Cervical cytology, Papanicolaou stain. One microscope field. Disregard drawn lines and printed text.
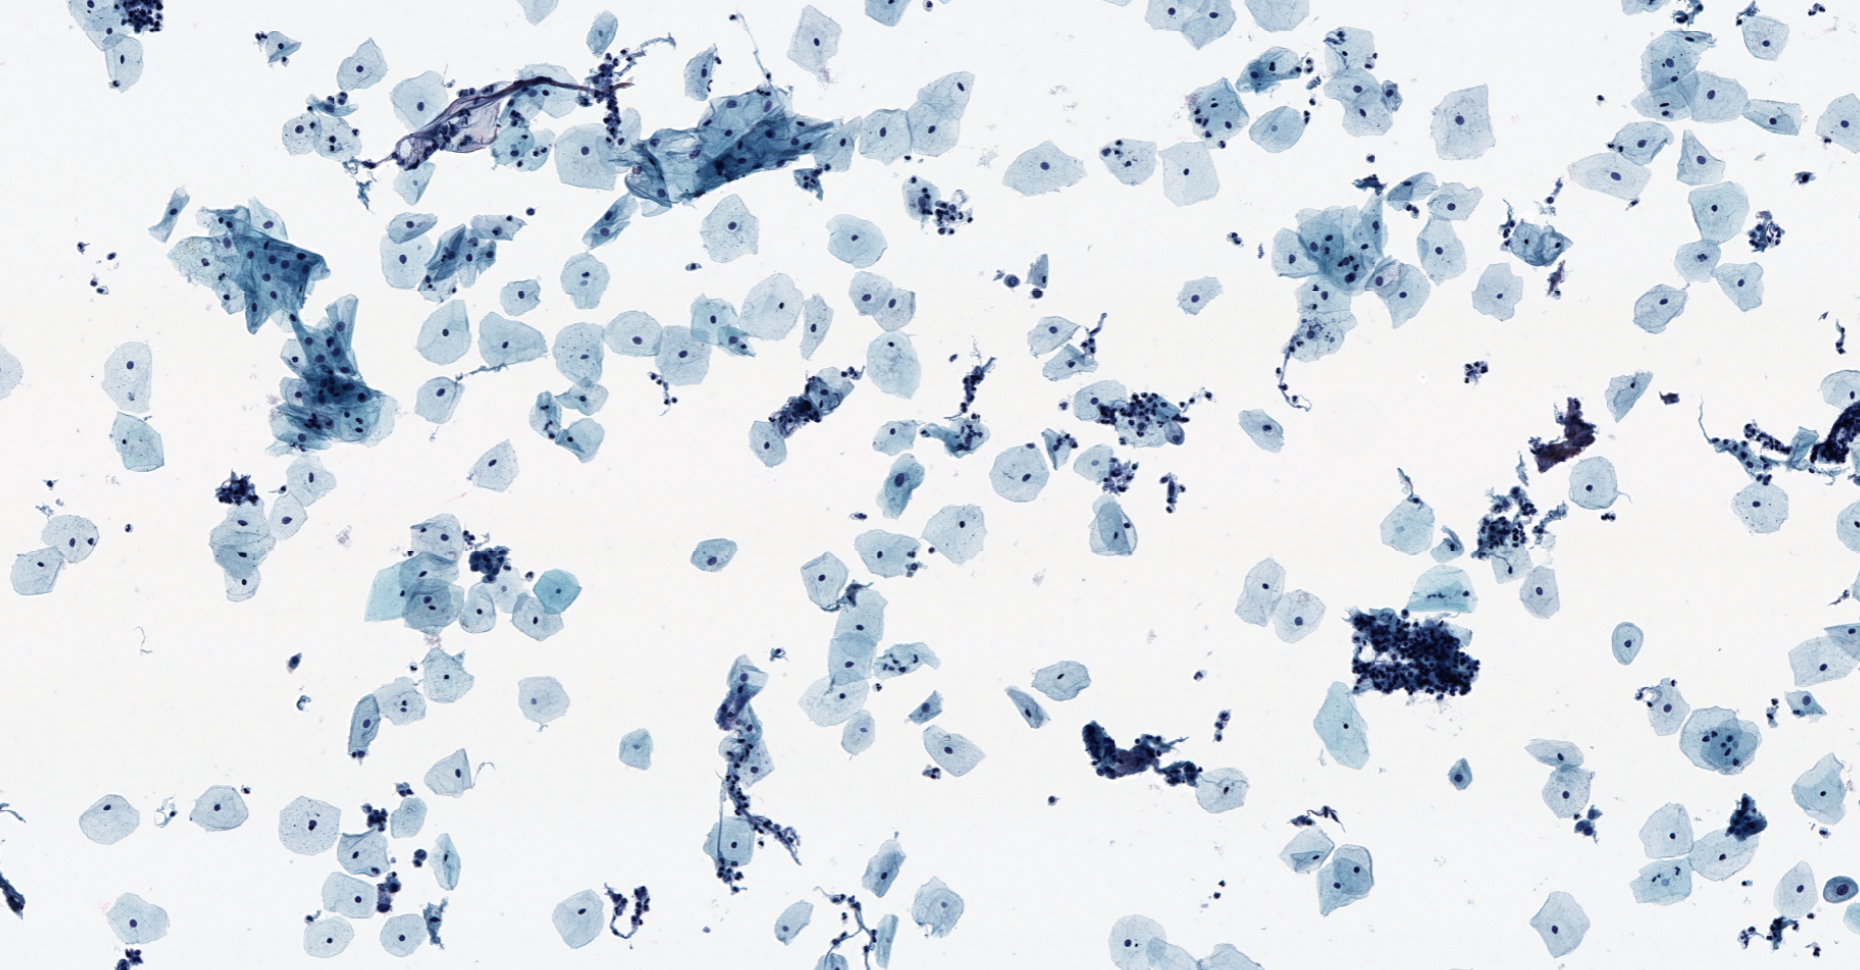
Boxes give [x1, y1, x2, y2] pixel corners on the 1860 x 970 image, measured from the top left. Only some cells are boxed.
Squamous metaplasia at [272, 642, 326, 688]
Neutrophil(s) at [919, 760, 954, 794]
Neutrophil(s) at [925, 192, 983, 258]
Neutrophil(s) at [1437, 348, 1518, 416]
Squamous metaplasia at [1565, 803, 1632, 865]